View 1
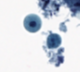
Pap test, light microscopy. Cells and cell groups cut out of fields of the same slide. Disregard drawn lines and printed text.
This shows squamous metaplasia.
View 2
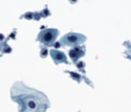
Squamous metaplasia.
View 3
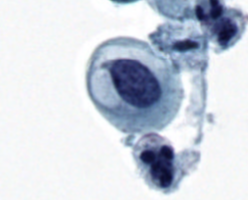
Seen here: ASC-US (category: epithelial cell abnormality, squamous).
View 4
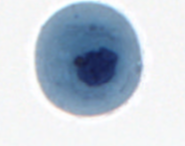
This shows squamous metaplasia.
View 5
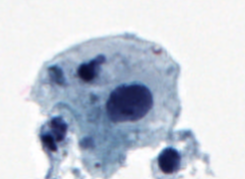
Read as intermediate squamous cell(s).
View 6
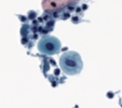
Squamous metaplasia.
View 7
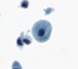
Read as squamous metaplasia.
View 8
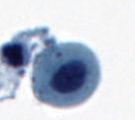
The finding here is squamous metaplasia.